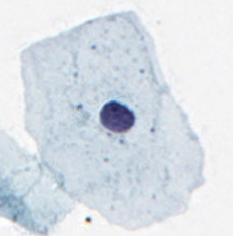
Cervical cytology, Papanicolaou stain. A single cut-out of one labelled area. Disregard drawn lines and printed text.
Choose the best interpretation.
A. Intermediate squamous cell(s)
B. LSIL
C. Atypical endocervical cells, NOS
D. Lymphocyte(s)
A. Intermediate squamous cell(s)